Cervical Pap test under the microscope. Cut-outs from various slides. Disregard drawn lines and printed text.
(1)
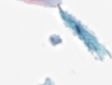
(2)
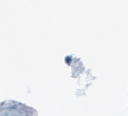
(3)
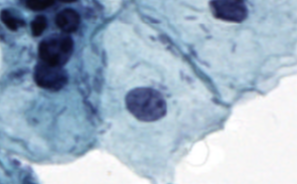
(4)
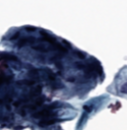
Image 1: Trichomonas vaginalis
Image 2: Trichomonas vaginalis
Image 3: intermediate squamous cell(s)
Image 4: intermediate squamous cell(s)